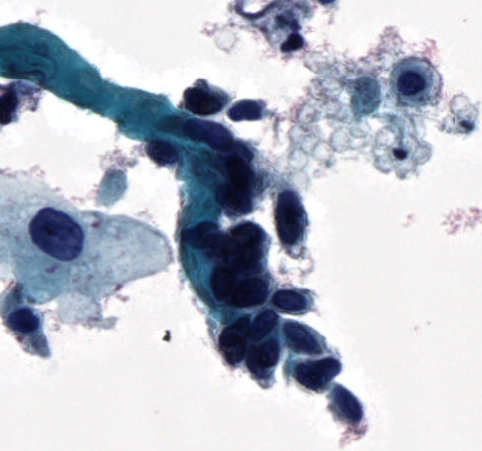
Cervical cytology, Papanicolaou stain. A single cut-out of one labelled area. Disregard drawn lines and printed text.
This shows low-grade squamous intraepithelial lesion (LSIL).